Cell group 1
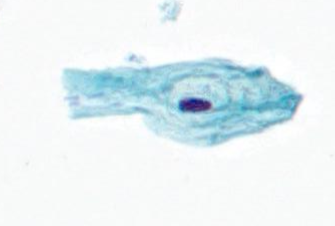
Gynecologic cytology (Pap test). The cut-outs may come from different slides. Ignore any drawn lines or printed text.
{"finding": "superficial squamous cell(s)", "category": "normal cellular component"}
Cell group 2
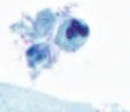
{"finding": "neutrophil(s)"}
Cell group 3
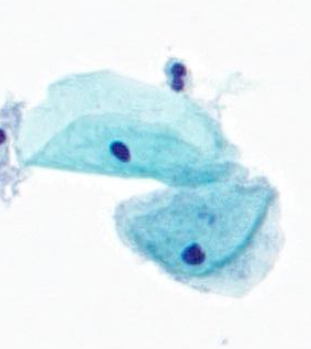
{"finding": "superficial squamous cell(s)", "category": "normal cellular component"}